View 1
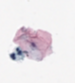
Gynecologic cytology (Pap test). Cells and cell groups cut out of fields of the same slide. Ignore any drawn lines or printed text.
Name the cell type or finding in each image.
Superficial squamous cell(s).
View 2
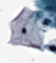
This shows superficial squamous cell(s).
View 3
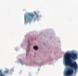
Read as superficial squamous cell(s).
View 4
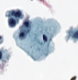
This shows intermediate squamous cell(s).
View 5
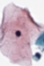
Interpretation: superficial squamous cell(s).
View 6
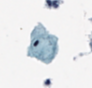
Interpretation: superficial squamous cell(s).
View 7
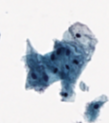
Read as intermediate squamous cell(s).
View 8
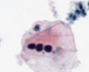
Superficial squamous cell(s).